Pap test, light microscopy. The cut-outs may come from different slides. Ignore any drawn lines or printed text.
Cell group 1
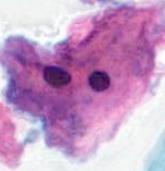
Superficial squamous cell(s). Category: normal cellular component.
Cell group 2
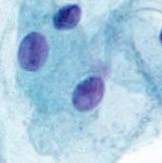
Intermediate squamous cell(s).
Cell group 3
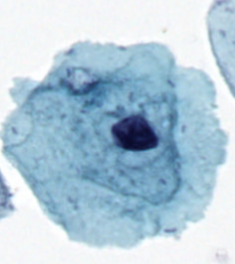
This shows intermediate squamous cell(s).
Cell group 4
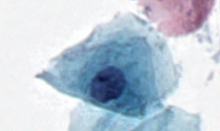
Intermediate squamous cell(s). Category: normal cellular component.
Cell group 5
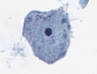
Shift in flora suggestive of bacterial vaginosis.